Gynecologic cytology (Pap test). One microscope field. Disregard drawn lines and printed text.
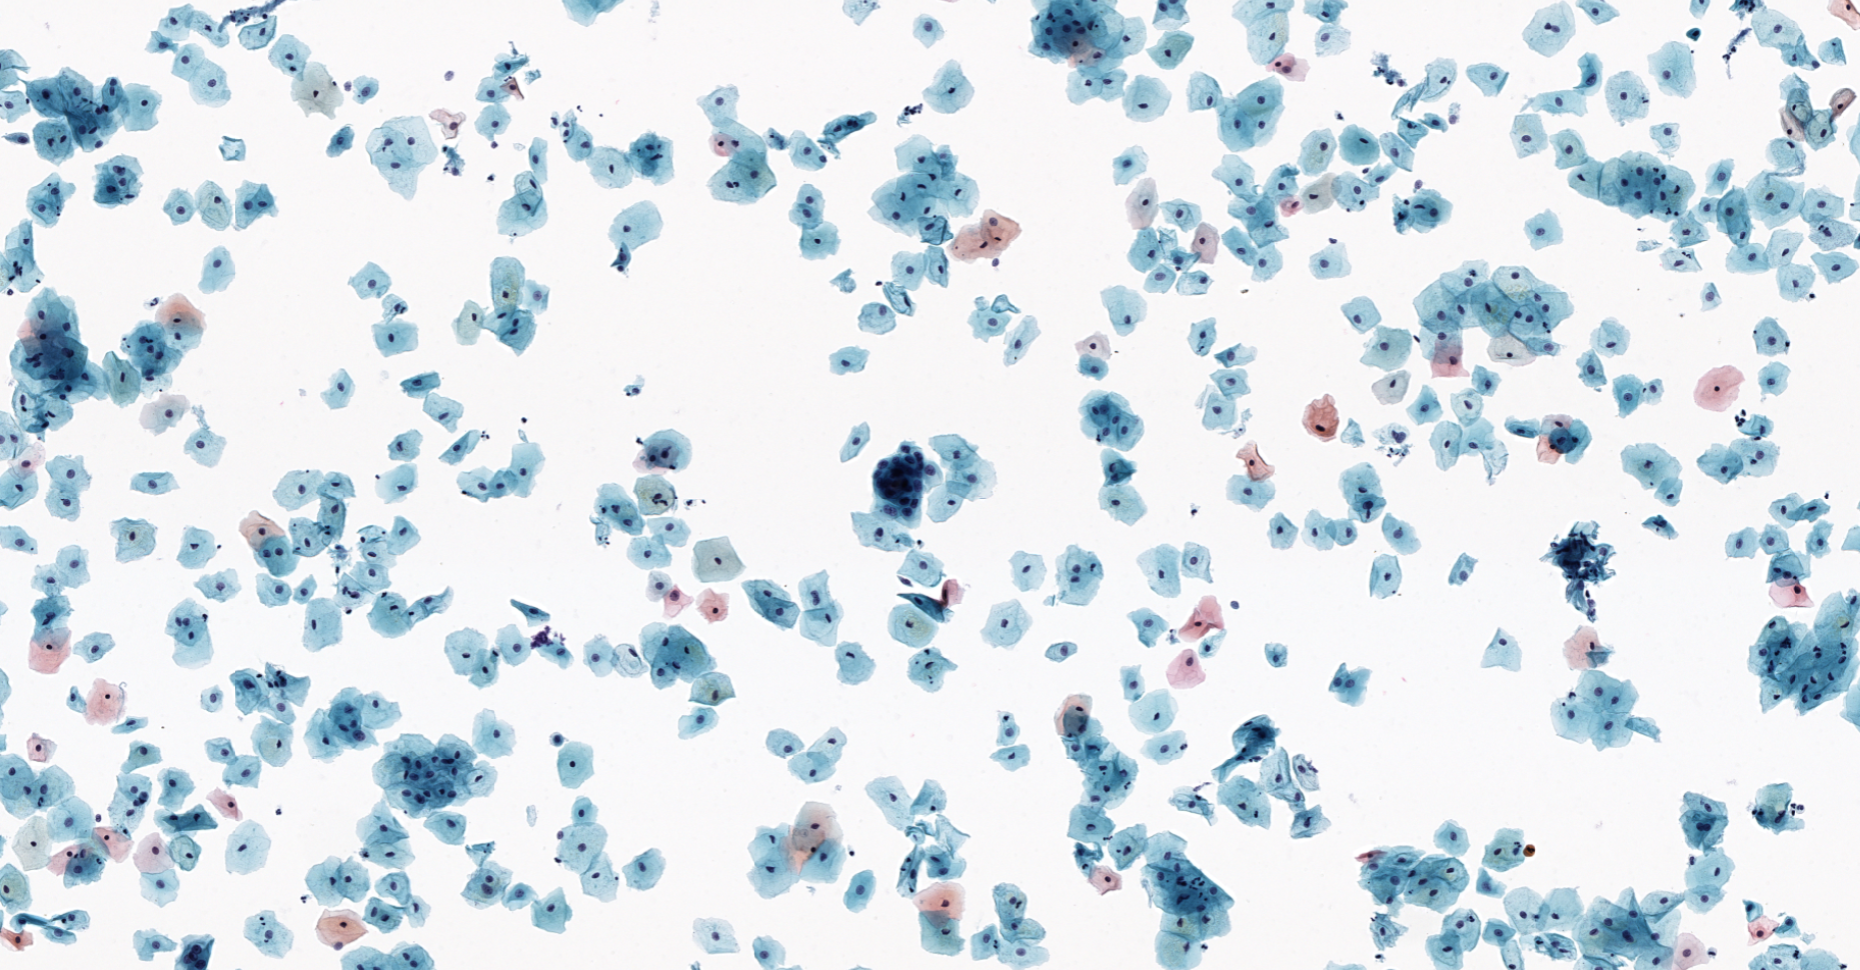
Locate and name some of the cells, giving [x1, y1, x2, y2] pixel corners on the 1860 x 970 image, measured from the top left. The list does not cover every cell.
- [859, 421, 951, 536]: LSIL